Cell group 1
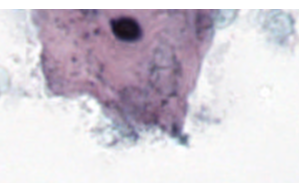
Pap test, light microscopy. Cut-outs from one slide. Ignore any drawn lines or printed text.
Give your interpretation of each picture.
This shows superficial squamous cell(s).
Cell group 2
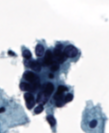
Adenocarcinoma in situ (AIS).
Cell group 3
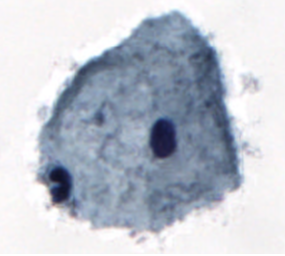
This shows superficial squamous cell(s).
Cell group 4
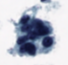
Interpretation: adenocarcinoma in situ (AIS).
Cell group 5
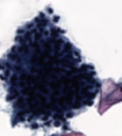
Read as endocervical glandular cell(s).
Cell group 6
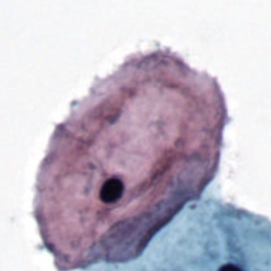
The finding here is superficial squamous cell(s).
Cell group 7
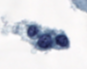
This shows endocervical glandular cell(s).
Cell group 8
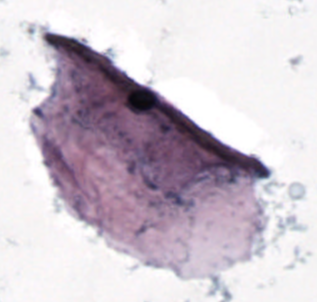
The finding here is superficial squamous cell(s).